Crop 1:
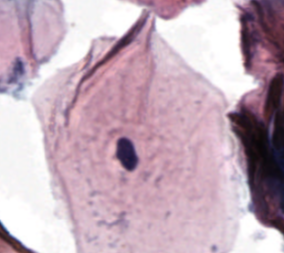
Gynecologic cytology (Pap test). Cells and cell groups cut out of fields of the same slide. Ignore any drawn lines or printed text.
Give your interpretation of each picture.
This shows superficial squamous cell(s).
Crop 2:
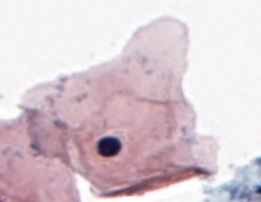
Interpretation: superficial squamous cell(s).
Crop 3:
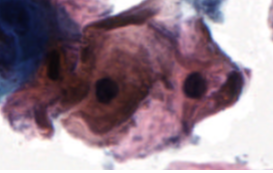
Superficial squamous cell(s).
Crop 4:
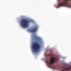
Read as squamous metaplasia.
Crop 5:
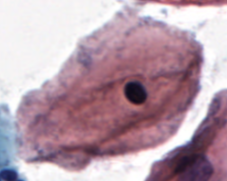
The finding here is superficial squamous cell(s).